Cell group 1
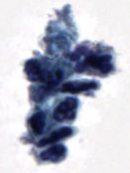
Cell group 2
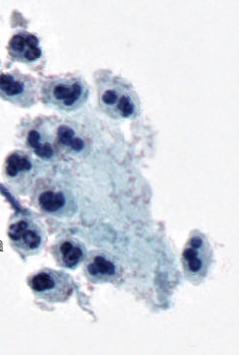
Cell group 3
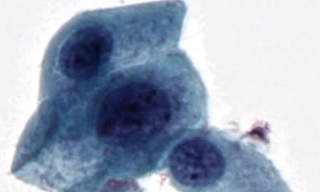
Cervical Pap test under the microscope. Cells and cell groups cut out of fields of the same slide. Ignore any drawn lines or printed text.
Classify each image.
Cell group 1: polymorphonuclear neutrophil(s)
Cell group 2: polymorphonuclear neutrophil(s)
Cell group 3: squamous metaplasia